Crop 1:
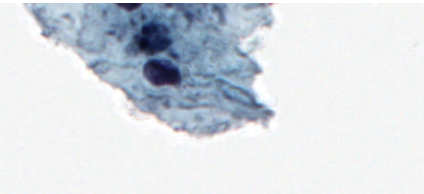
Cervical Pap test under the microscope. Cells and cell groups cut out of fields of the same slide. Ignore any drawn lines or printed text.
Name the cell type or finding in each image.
This shows intermediate squamous cell(s).
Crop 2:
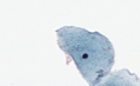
Interpretation: superficial squamous cell(s).